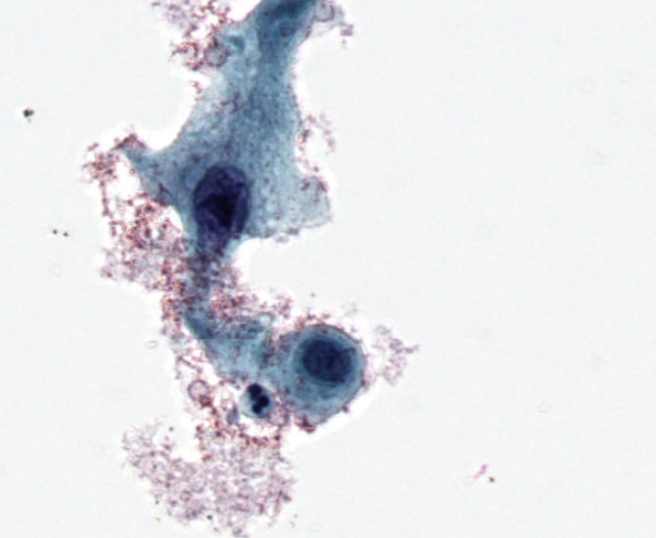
Gynecologic cytology (Pap test).
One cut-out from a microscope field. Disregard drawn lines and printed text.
ASC-US. Category: epithelial cell abnormality, squamous.